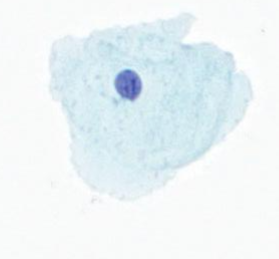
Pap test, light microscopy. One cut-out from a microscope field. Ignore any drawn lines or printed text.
Intermediate squamous cell(s).